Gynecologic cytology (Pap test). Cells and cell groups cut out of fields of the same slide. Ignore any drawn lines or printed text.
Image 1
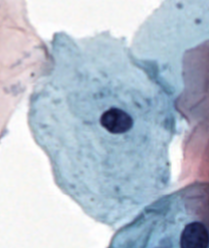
Finding: intermediate squamous cell(s)
Category: normal cellular component
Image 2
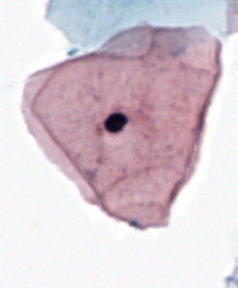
Finding: superficial squamous cell(s)
Category: normal cellular component
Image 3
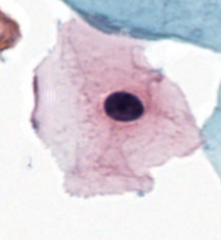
Finding: superficial squamous cell(s)
Category: normal cellular component
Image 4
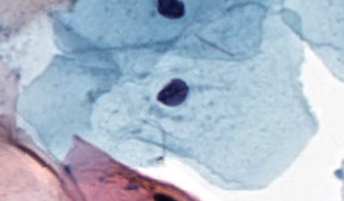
Finding: superficial squamous cell(s)
Category: normal cellular component
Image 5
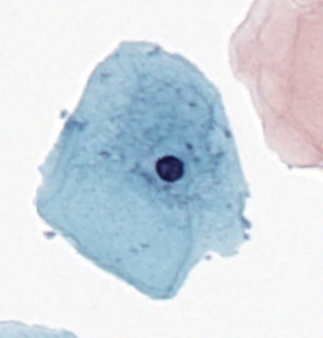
Finding: intermediate squamous cell(s)
Category: normal cellular component